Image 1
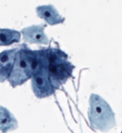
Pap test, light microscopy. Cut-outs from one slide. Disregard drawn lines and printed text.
The finding here is Candida spp.
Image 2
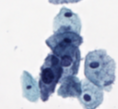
LSIL.
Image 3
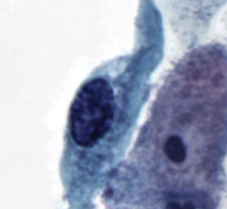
Interpretation: ASC-H.
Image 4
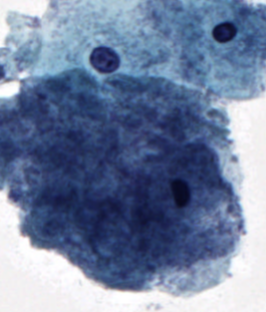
Read as Gardnerella vaginalis.
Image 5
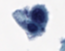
ASC-H. Category: epithelial cell abnormality, squamous.